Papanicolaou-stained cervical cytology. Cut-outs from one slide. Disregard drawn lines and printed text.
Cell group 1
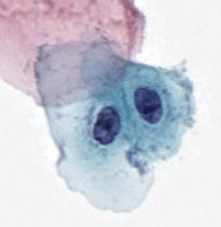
Read as intermediate squamous cell(s).
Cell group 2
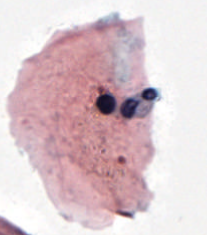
This shows superficial squamous cell(s).
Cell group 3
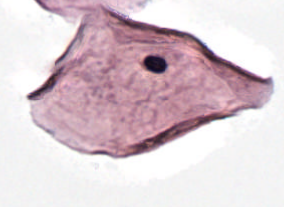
Superficial squamous cell(s).